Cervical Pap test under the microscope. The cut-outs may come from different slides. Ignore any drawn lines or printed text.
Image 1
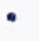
Finding: polymorphonuclear neutrophil(s)
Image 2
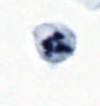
Finding: polymorphonuclear neutrophil(s)
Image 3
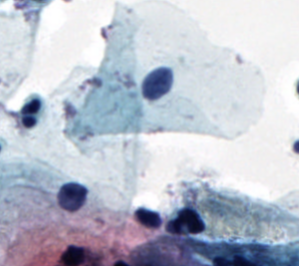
Finding: intermediate squamous cell(s)
Category: normal cellular component
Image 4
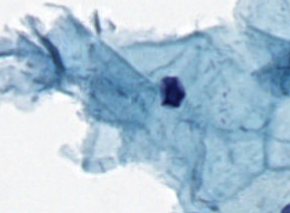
Finding: intermediate squamous cell(s)
Category: normal cellular component
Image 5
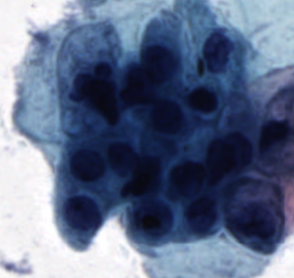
Finding: endocervical glandular cell(s)
Category: normal cellular component